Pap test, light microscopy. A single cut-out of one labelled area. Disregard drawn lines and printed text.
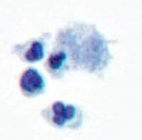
Finding: polymorphonuclear neutrophil(s)